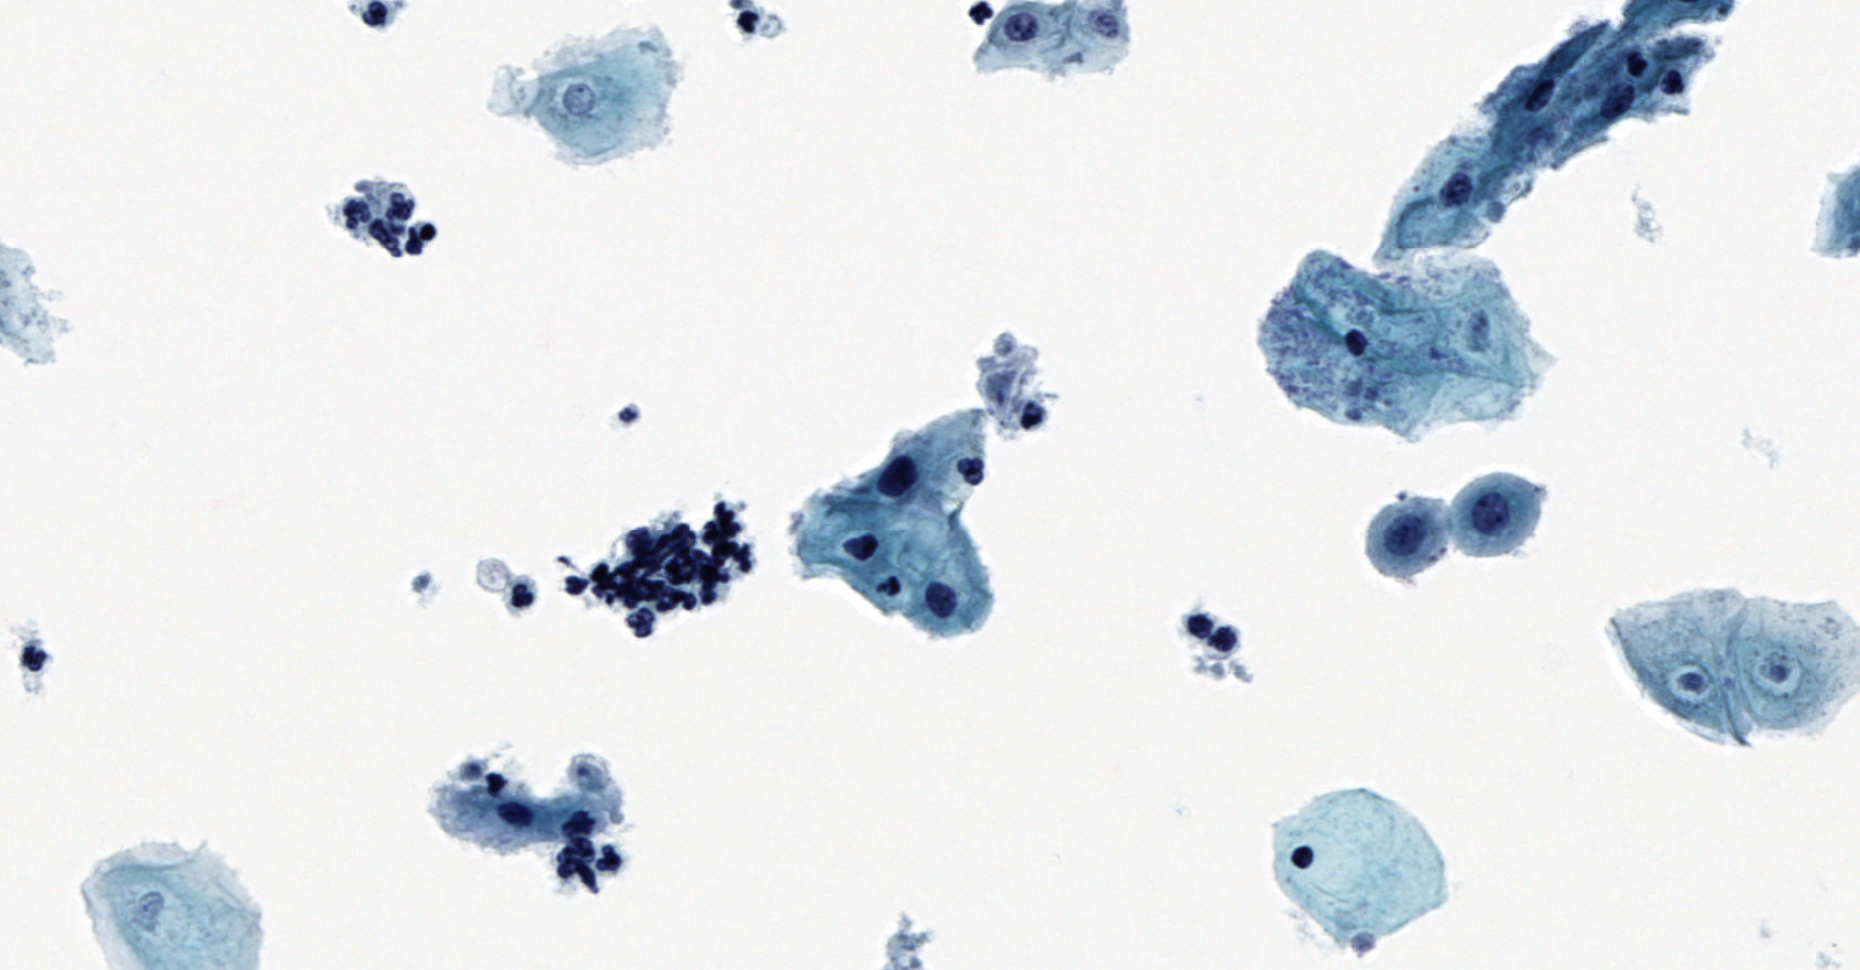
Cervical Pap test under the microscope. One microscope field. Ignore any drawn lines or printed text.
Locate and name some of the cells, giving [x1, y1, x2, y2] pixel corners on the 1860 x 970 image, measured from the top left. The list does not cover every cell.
- [739, 399, 1130, 689]: ASC-US
- [1250, 217, 1604, 447]: Gardnerella vaginalis (shift in flora suggestive of bacterial vaginosis)
- [1250, 746, 1554, 970]: superficial squamous cell(s)
- [1355, 455, 1591, 635]: parabasal cell(s)